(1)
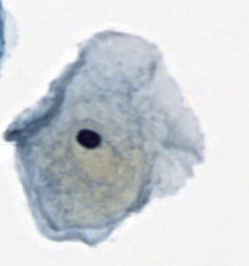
Pap test, light microscopy.
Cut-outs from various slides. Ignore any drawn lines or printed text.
Finding: pregnancy-associated change
Category: non-neoplastic finding
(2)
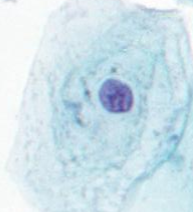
Finding: intermediate squamous cell(s)
Category: normal cellular component
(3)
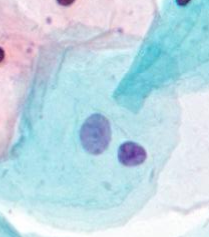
Finding: intermediate squamous cell(s)
Category: normal cellular component